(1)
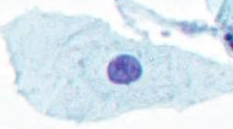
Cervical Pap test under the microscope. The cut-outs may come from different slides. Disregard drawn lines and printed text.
Read as intermediate squamous cell(s).
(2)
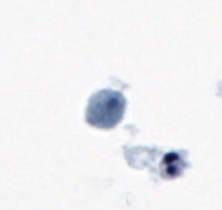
Interpretation: Trichomonas vaginalis.
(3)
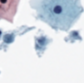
The finding here is Trichomonas vaginalis.